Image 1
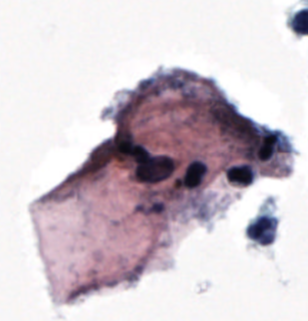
Cervical Pap test under the microscope.
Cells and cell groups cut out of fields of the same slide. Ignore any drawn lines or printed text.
{"finding": "superficial squamous cell(s)", "category": "normal cellular component"}
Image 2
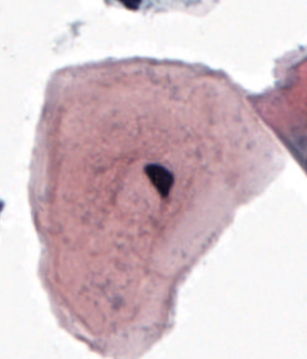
{"finding": "superficial squamous cell(s)", "category": "normal cellular component"}
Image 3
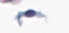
{"finding": "endocervical cell(s)", "category": "normal cellular component"}
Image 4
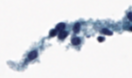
{"finding": "endocervical cell(s)", "category": "normal cellular component"}
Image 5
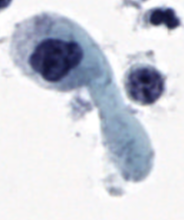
{"finding": "ASC-H", "category": "epithelial cell abnormality, squamous"}
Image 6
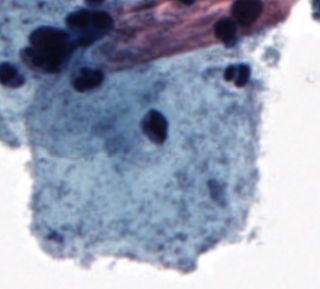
{"finding": "Gardnerella vaginalis", "category": "organism"}
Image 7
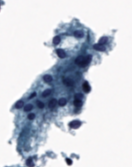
{"finding": "endocervical cell(s)", "category": "normal cellular component"}
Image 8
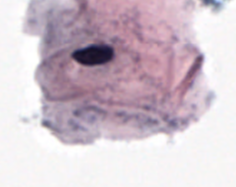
{"finding": "superficial squamous cell(s)", "category": "normal cellular component"}